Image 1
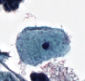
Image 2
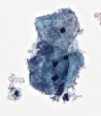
Gynecologic cytology (Pap test).
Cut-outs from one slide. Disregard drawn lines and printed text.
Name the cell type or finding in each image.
Image 1: Gardnerella vaginalis (shift in flora suggestive of bacterial vaginosis)
Image 2: Gardnerella vaginalis (shift in flora suggestive of bacterial vaginosis)